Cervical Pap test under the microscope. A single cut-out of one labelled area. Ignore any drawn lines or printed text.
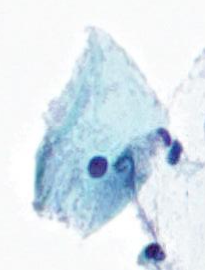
This shows shift in flora suggestive of bacterial vaginosis.